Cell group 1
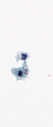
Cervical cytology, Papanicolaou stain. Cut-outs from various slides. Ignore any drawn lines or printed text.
Finding: neutrophil(s)
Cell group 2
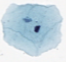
Finding: superficial squamous cell(s)
Category: normal cellular component
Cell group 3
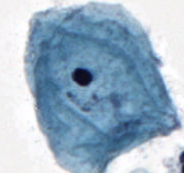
Finding: superficial squamous cell(s)
Category: normal cellular component
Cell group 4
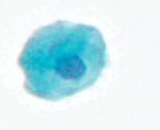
Finding: squamous metaplasia
Category: non-neoplastic finding
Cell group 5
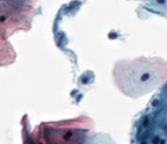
Finding: Trichomonas vaginalis
Category: organism
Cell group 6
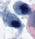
Finding: endocervical cell(s)
Category: normal cellular component